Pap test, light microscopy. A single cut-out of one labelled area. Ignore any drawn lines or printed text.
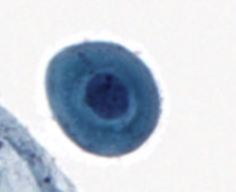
Finding: squamous metaplasia
Category: non-neoplastic finding